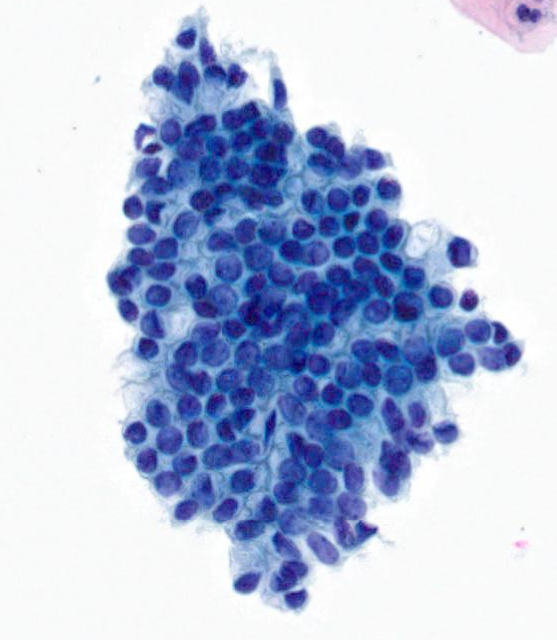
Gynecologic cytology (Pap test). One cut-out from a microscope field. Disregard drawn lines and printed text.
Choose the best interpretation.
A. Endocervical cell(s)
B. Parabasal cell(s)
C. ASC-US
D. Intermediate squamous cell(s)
A. Endocervical cell(s)